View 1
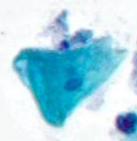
Cervical cytology, Papanicolaou stain.
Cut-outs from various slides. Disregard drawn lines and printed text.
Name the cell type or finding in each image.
Interpretation: superficial squamous cell(s).
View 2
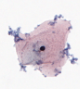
The finding here is superficial squamous cell(s).
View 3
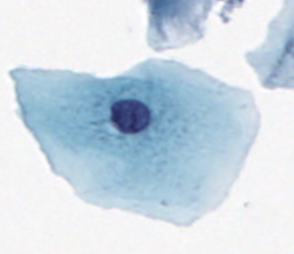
Seen here: intermediate squamous cell(s) (category: normal cellular component).
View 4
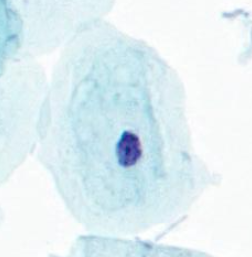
Interpretation: superficial squamous cell(s).